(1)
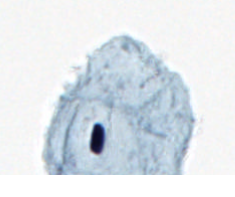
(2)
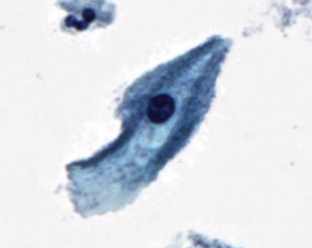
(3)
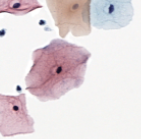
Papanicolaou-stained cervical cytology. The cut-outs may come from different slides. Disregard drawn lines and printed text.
{"image_1": "superficial squamous cell(s)", "image_2": "intermediate squamous cell(s)", "image_3": "superficial squamous cell(s)"}